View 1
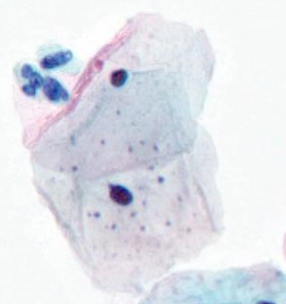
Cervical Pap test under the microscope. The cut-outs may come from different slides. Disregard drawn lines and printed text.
{"finding": "superficial squamous cell(s)", "category": "normal cellular component"}
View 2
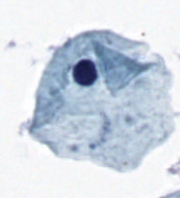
{"finding": "intermediate squamous cell(s)", "category": "normal cellular component"}
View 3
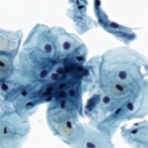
{"finding": "ASC-US", "category": "epithelial cell abnormality, squamous"}